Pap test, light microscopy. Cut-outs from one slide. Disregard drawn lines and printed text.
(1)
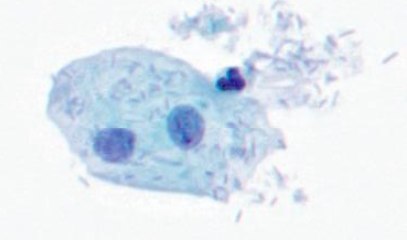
Finding: intermediate squamous cell(s)
Category: normal cellular component
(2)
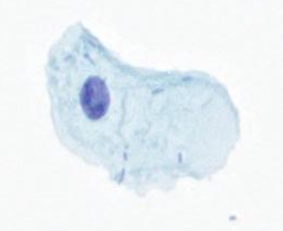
Finding: intermediate squamous cell(s)
Category: normal cellular component
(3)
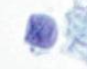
Finding: lymphocyte(s)